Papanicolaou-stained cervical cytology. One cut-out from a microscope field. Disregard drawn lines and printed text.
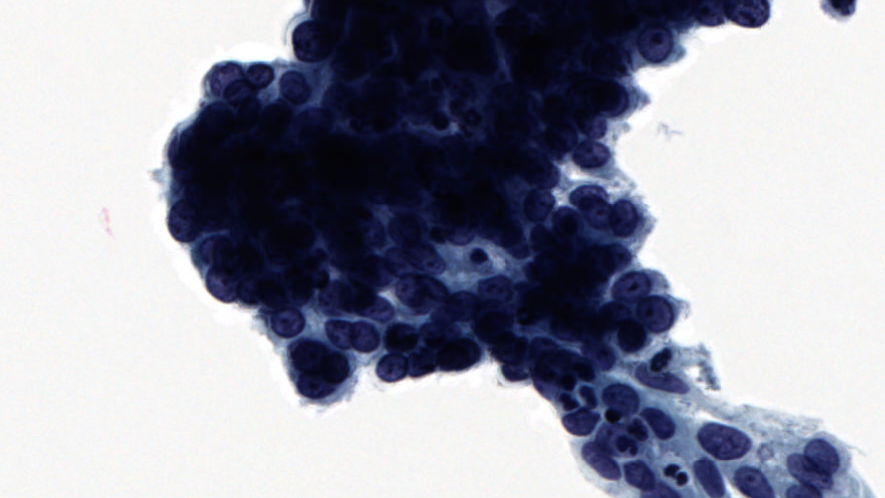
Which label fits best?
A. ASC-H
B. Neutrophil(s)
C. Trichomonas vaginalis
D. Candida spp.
A. ASC-H